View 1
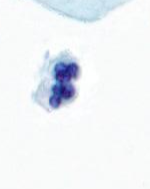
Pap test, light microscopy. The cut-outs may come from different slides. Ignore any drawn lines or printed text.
Neutrophil(s).
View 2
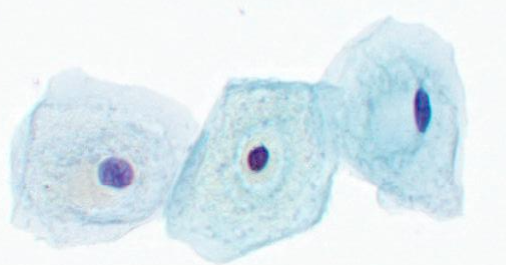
The finding here is superficial squamous cell(s).
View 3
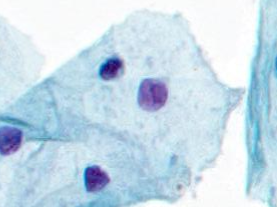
The finding here is intermediate squamous cell(s).